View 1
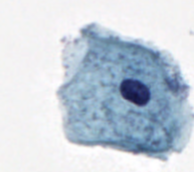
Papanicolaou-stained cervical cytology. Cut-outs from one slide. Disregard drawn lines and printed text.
Finding: intermediate squamous cell(s)
Category: normal cellular component
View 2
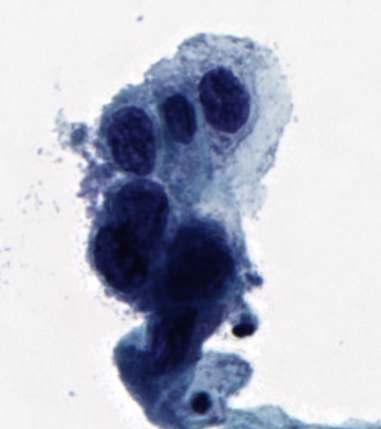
Finding: atypical squamous cells, cannot exclude HSIL (ASC-H)
Category: epithelial cell abnormality, squamous
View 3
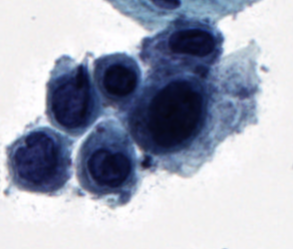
Finding: atypical squamous cells, cannot exclude HSIL (ASC-H)
Category: epithelial cell abnormality, squamous
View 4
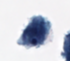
Finding: atypical squamous cells, cannot exclude HSIL (ASC-H)
Category: epithelial cell abnormality, squamous
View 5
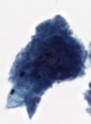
Finding: squamous metaplasia
Category: non-neoplastic finding